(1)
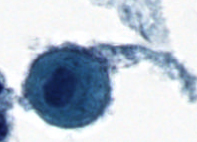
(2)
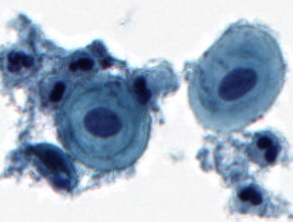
Gynecologic cytology (Pap test).
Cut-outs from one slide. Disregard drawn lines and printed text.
Image 1: parabasal cell(s)
Image 2: parabasal cell(s)